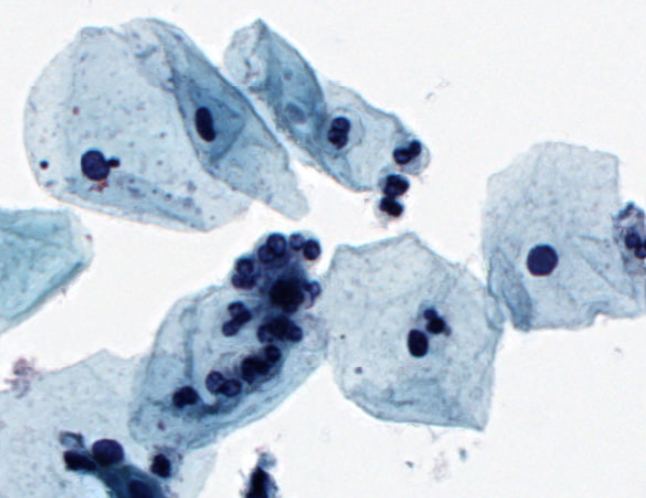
Cervical Pap test under the microscope.
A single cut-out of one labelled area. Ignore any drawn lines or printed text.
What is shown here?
Interpretation: superficial squamous cell(s).